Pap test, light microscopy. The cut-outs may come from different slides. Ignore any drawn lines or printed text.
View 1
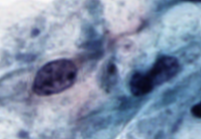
Finding: squamous cell(s) with repair
Category: non-neoplastic finding
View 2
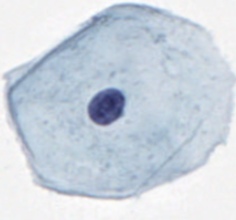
Finding: intermediate squamous cell(s)
Category: normal cellular component
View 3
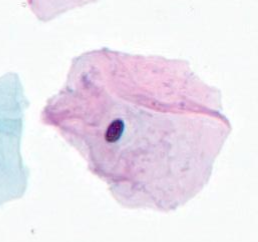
Finding: superficial squamous cell(s)
Category: normal cellular component
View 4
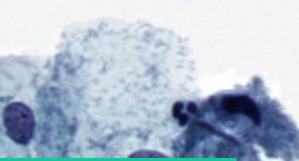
Finding: Candida spp.
Category: organism
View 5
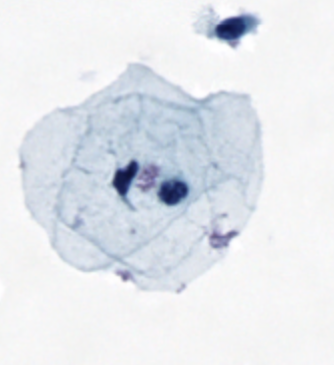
Finding: superficial squamous cell(s)
Category: normal cellular component
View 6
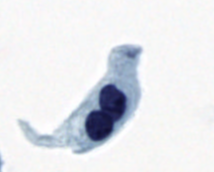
Finding: ASC-H
Category: epithelial cell abnormality, squamous
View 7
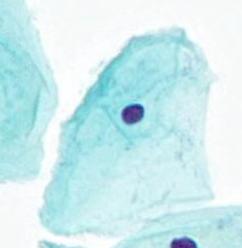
Finding: superficial squamous cell(s)
Category: normal cellular component
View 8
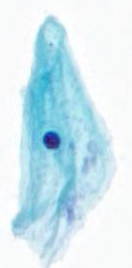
Finding: superficial squamous cell(s)
Category: normal cellular component